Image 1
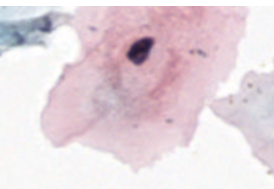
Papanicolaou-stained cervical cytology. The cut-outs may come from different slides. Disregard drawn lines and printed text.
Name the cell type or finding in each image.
Interpretation: superficial squamous cell(s).
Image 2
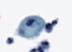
Seen here: squamous metaplasia (category: non-neoplastic finding).
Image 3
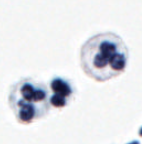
Interpretation: polymorphonuclear neutrophil(s).
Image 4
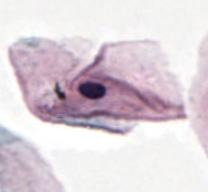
Read as superficial squamous cell(s).